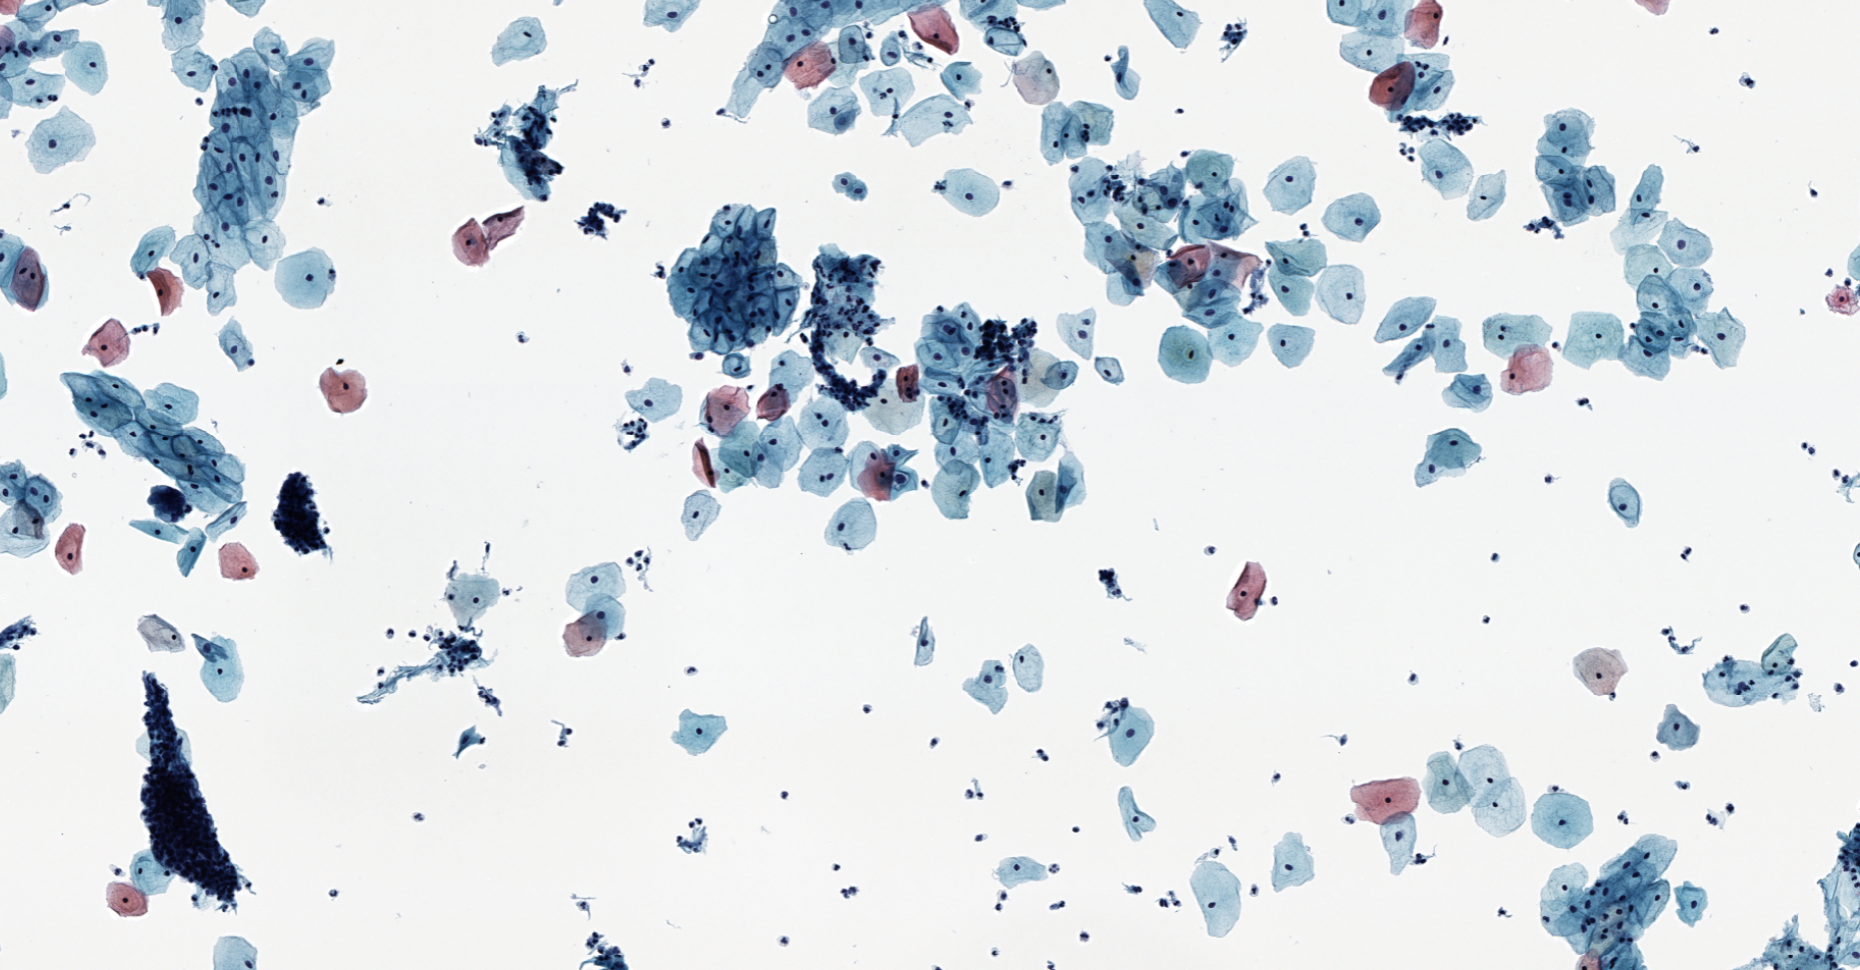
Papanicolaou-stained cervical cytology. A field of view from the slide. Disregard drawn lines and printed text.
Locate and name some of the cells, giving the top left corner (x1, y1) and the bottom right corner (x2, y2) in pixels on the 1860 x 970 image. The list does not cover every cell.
- x1=176, y1=68, x2=340, y2=244: intermediate squamous cell(s)
- x1=928, y1=403, x2=1118, y2=537: intermediate squamous cell(s)
- x1=1267, y1=186, x2=1413, y2=380: intermediate squamous cell(s)